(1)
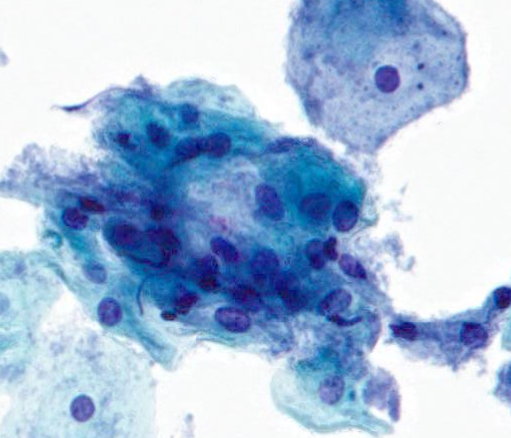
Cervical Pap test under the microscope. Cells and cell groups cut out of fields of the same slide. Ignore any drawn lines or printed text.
Gardnerella vaginalis.
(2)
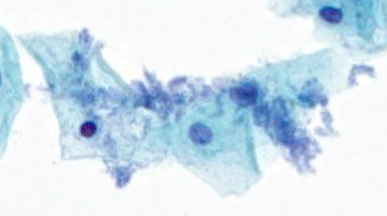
Gardnerella vaginalis.
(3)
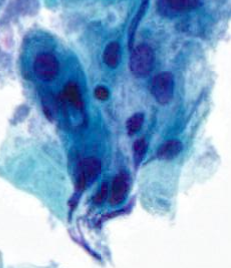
Interpretation: squamous metaplasia.